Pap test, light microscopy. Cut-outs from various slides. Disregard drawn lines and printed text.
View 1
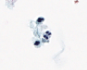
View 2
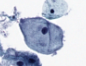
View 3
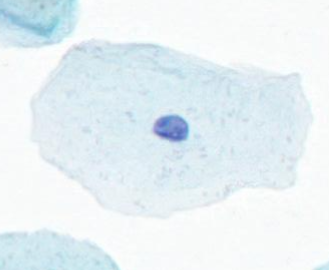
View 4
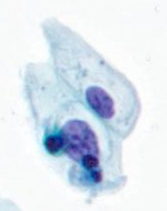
View 1: polymorphonuclear neutrophil(s)
View 2: shift in flora suggestive of bacterial vaginosis
View 3: intermediate squamous cell(s)
View 4: LSIL